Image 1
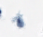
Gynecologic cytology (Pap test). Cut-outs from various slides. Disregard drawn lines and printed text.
The finding here is Trichomonas vaginalis.
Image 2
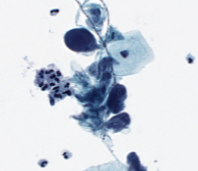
Read as Candida spp.
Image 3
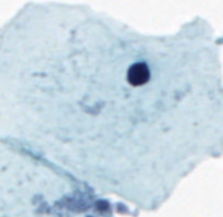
Superficial squamous cell(s). Category: normal cellular component.
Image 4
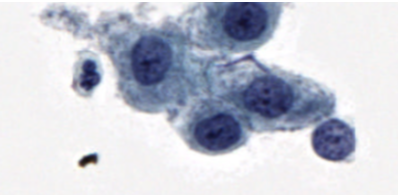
Seen here: ASC-H (category: epithelial cell abnormality, squamous).
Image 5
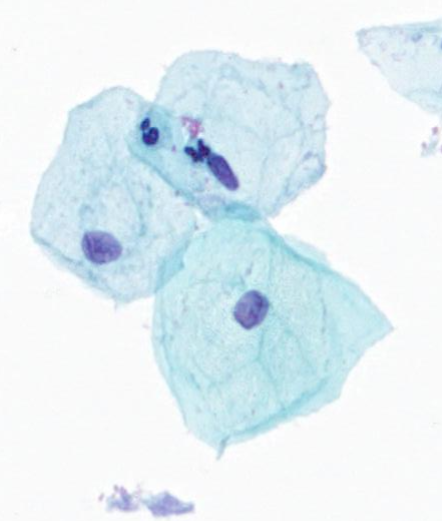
Interpretation: intermediate squamous cell(s).
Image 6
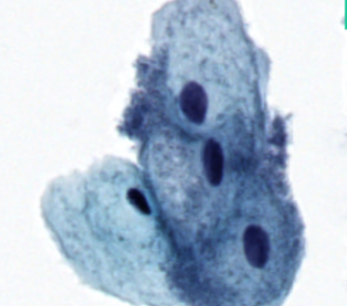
The finding here is intermediate squamous cell(s).